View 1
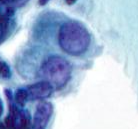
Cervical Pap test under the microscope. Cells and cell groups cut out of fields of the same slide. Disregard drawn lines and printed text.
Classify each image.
Seen here: endocervical cell(s) (category: normal cellular component).
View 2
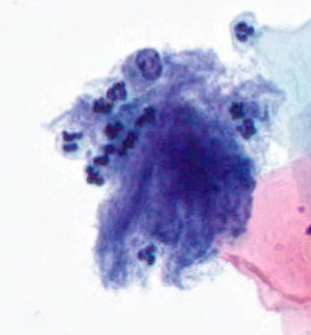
Read as Actinomyces spp.
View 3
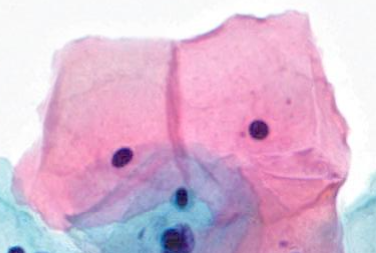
This shows superficial squamous cell(s).
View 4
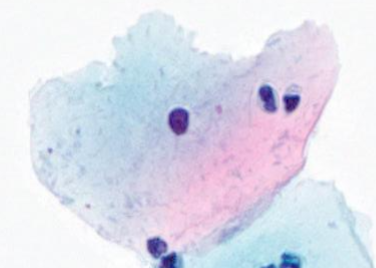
This shows superficial squamous cell(s).